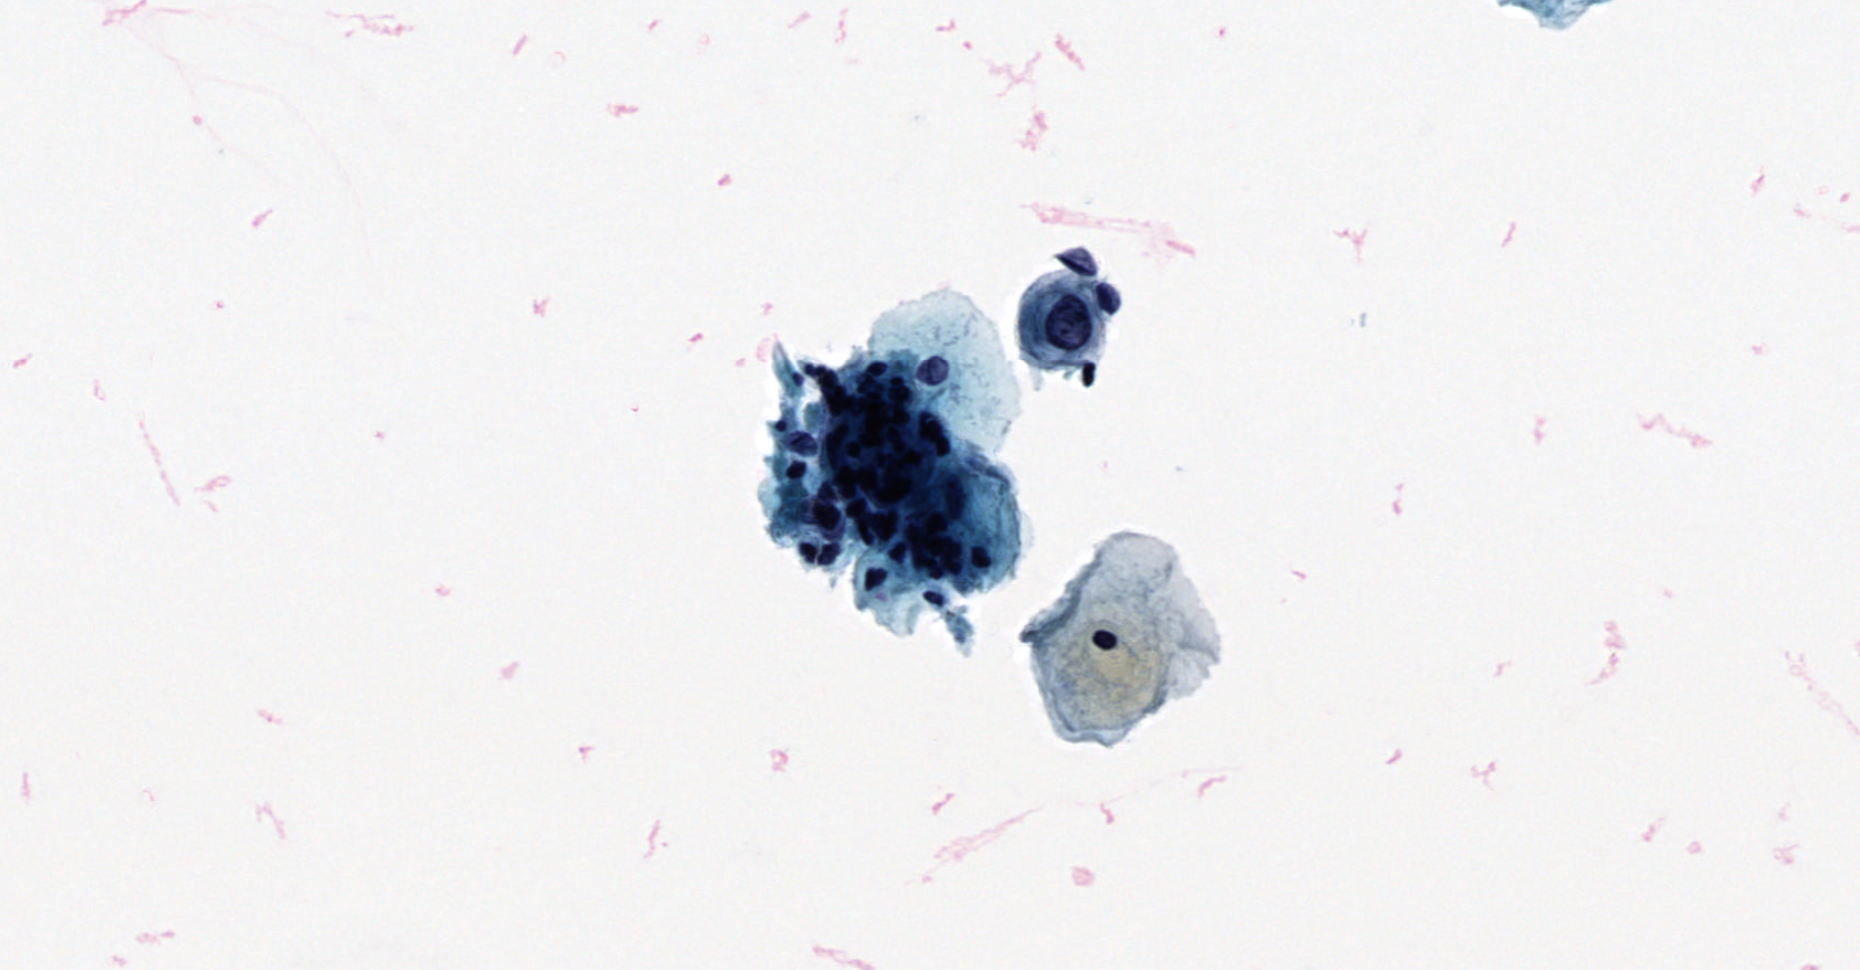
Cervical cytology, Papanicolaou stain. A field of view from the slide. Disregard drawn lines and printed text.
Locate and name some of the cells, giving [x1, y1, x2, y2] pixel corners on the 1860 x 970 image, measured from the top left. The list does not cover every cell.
1. Atypical squamous cells, cannot exclude HSIL (ASC-H): [988, 209, 1167, 410]
2. Pregnancy-associated change: [1016, 501, 1265, 768]